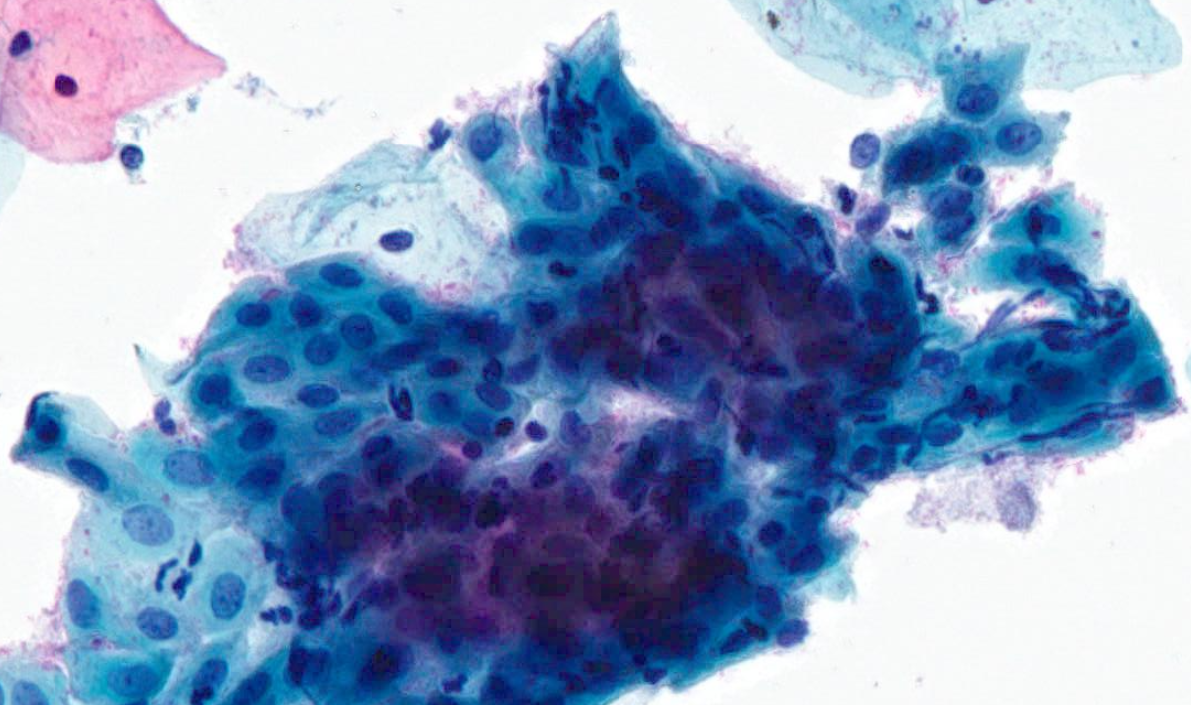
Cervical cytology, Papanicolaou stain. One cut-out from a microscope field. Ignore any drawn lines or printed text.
{"finding": "squamous metaplasia", "category": "non-neoplastic finding"}